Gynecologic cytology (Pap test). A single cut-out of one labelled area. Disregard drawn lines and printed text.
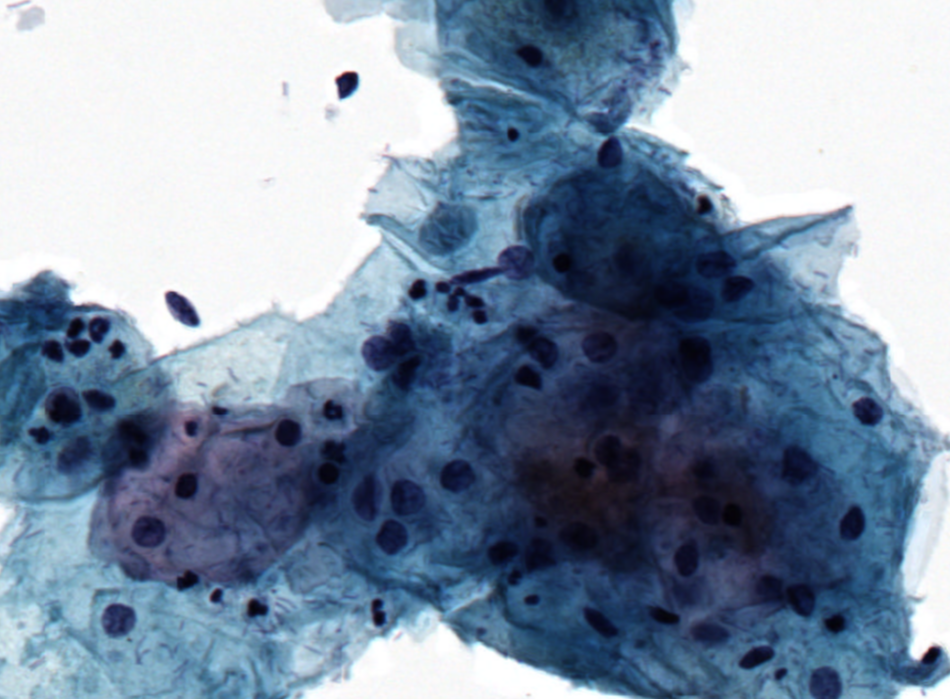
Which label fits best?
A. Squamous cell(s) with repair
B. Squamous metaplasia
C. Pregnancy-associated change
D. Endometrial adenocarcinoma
A. Squamous cell(s) with repair